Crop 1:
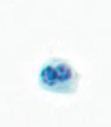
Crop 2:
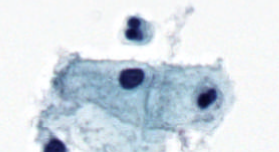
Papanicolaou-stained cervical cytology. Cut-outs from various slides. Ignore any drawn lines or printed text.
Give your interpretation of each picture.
Crop 1: neutrophil(s)
Crop 2: superficial squamous cell(s)